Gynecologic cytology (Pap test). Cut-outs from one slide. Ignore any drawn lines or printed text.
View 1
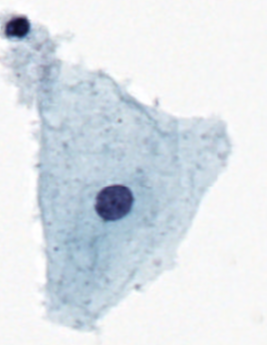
Finding: intermediate squamous cell(s)
Category: normal cellular component
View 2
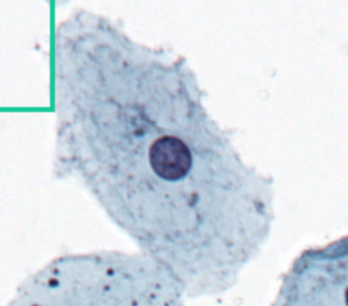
Finding: intermediate squamous cell(s)
Category: normal cellular component
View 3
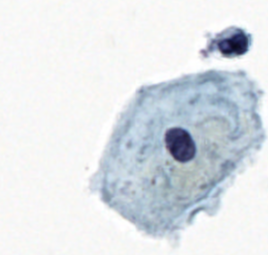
Finding: intermediate squamous cell(s)
Category: normal cellular component